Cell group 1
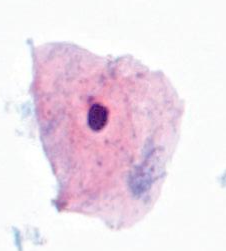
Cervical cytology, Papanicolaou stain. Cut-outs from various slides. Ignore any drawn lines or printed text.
This shows superficial squamous cell(s).
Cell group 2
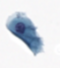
Read as squamous metaplasia.
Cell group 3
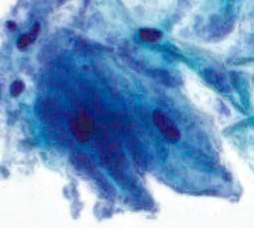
Shift in flora suggestive of bacterial vaginosis.
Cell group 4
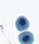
Read as parabasal cell(s).
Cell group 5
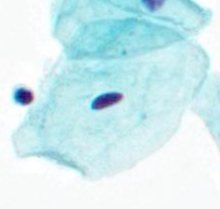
Superficial squamous cell(s).